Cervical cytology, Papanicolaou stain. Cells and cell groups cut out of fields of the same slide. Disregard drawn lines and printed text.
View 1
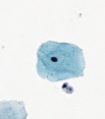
Interpretation: superficial squamous cell(s).
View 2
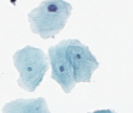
Superficial squamous cell(s).
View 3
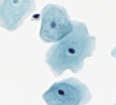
Read as superficial squamous cell(s).
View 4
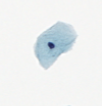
This shows superficial squamous cell(s).
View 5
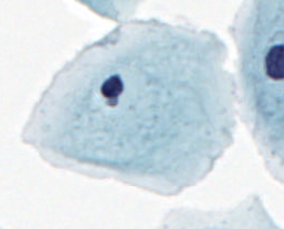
Interpretation: superficial squamous cell(s).